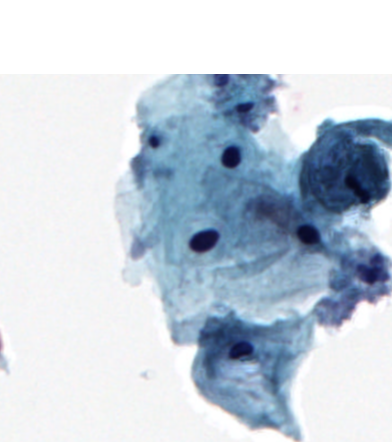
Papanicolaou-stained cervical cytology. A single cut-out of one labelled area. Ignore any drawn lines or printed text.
{"finding": "Gardnerella vaginalis", "category": "organism"}